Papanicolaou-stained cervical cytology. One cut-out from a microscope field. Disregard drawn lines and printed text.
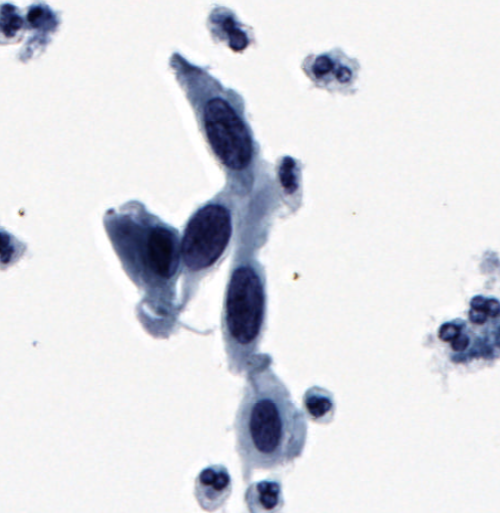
{"finding": "ASC-H", "category": "epithelial cell abnormality, squamous"}